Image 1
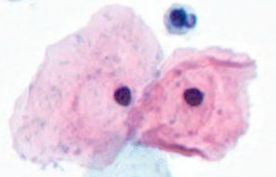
Cervical Pap test under the microscope.
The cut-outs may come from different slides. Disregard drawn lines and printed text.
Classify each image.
Seen here: superficial squamous cell(s) (category: normal cellular component).
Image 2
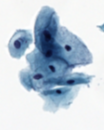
Seen here: intermediate squamous cell(s) (category: normal cellular component).
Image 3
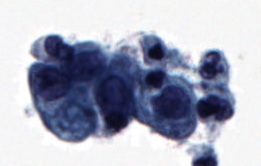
ASC-H. Category: epithelial cell abnormality, squamous.
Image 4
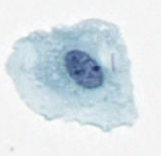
Intermediate squamous cell(s).
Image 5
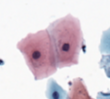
Interpretation: superficial squamous cell(s).